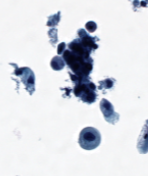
Pap test, light microscopy.
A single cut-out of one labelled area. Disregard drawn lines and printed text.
{"finding": "parabasal cell(s)", "category": "normal cellular component"}